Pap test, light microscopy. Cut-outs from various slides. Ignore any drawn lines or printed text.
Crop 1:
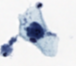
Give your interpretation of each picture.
The finding here is LSIL.
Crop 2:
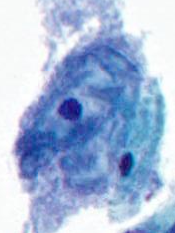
Seen here: shift in flora suggestive of bacterial vaginosis (category: organism).